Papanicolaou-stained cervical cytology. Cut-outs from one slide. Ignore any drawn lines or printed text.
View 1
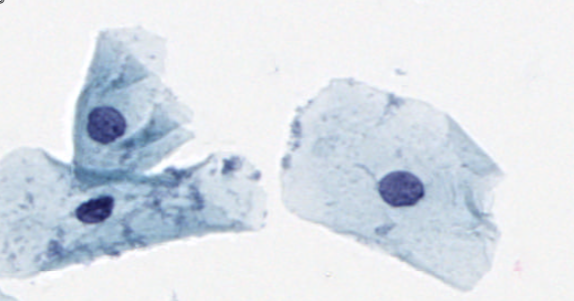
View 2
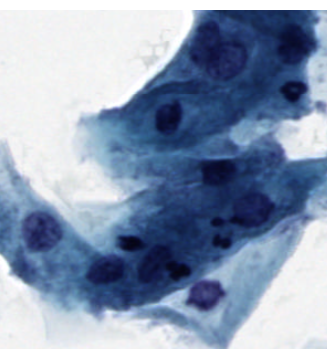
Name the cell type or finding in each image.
View 1: intermediate squamous cell(s)
View 2: intermediate squamous cell(s)